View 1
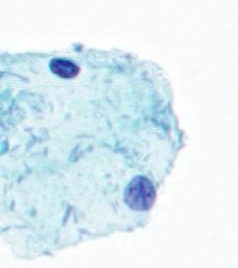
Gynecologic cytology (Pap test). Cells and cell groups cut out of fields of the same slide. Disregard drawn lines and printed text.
{"finding": "intermediate squamous cell(s)", "category": "normal cellular component"}
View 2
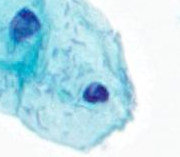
{"finding": "superficial squamous cell(s)", "category": "normal cellular component"}
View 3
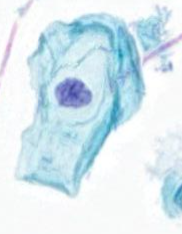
{"finding": "Candida spp.", "category": "organism"}
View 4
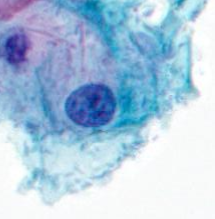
{"finding": "ASC-US", "category": "epithelial cell abnormality, squamous"}
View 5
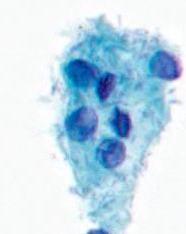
{"finding": "ASC-US", "category": "epithelial cell abnormality, squamous"}
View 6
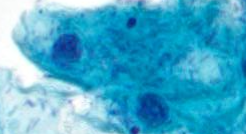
{"finding": "squamous metaplasia", "category": "non-neoplastic finding"}
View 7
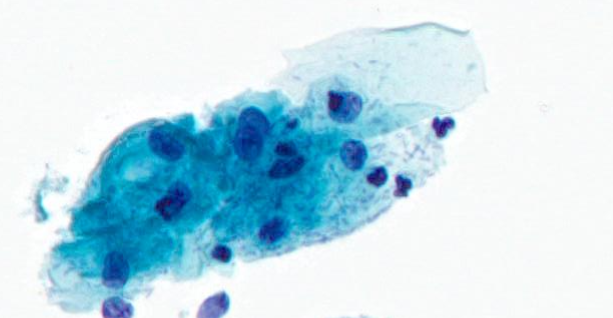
{"finding": "intermediate squamous cell(s)", "category": "normal cellular component"}
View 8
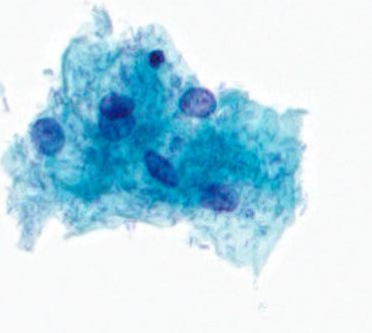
{"finding": "Gardnerella vaginalis", "category": "organism"}